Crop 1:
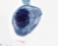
Gynecologic cytology (Pap test).
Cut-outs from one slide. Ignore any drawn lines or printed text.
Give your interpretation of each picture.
HSIL.
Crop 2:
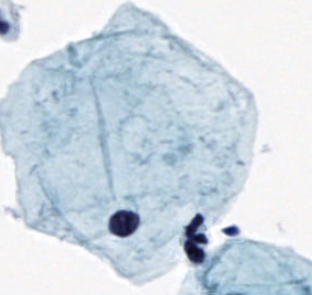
Interpretation: superficial squamous cell(s).
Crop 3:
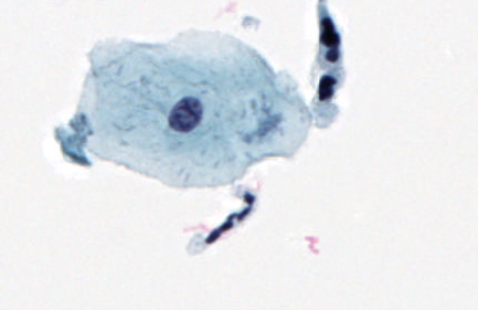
Interpretation: intermediate squamous cell(s).
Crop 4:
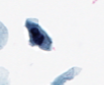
The finding here is HSIL.
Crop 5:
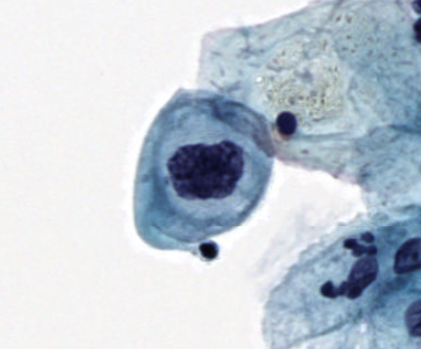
Read as atypical squamous cells, cannot exclude HSIL (ASC-H).